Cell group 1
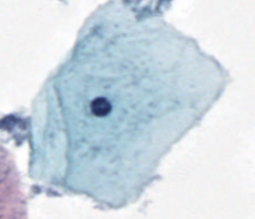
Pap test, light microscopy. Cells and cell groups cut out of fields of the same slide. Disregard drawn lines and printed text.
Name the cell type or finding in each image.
The finding here is superficial squamous cell(s).
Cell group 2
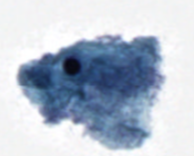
Seen here: shift in flora suggestive of bacterial vaginosis (category: organism).
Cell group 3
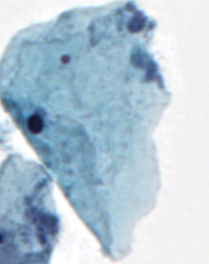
Superficial squamous cell(s).